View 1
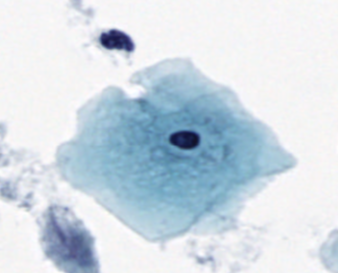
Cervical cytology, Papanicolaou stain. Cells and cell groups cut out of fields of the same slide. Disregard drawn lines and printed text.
Superficial squamous cell(s).
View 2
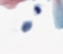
Interpretation: Trichomonas vaginalis.